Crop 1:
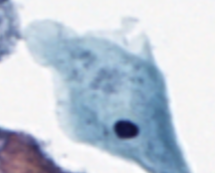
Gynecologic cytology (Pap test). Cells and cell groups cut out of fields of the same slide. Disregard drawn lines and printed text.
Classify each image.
This shows superficial squamous cell(s).
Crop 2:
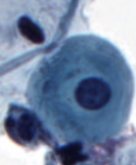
Squamous metaplasia. Category: non-neoplastic finding.
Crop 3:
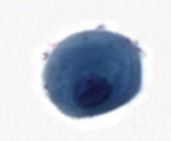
This shows squamous metaplasia.
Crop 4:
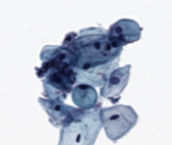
This shows squamous metaplasia.
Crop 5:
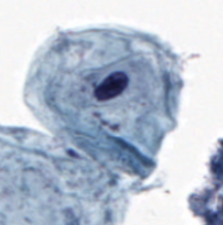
Seen here: intermediate squamous cell(s) (category: normal cellular component).